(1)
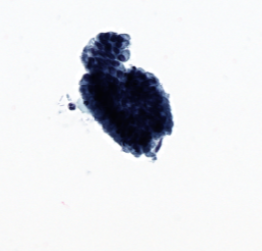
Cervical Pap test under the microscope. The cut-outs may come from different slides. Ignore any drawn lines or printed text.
{"finding": "ASC-US", "category": "epithelial cell abnormality, squamous"}
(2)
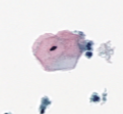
{"finding": "superficial squamous cell(s)", "category": "normal cellular component"}
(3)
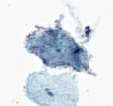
{"finding": "Gardnerella vaginalis", "category": "organism"}
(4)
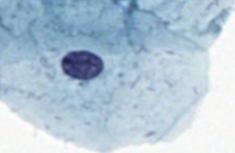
{"finding": "intermediate squamous cell(s)", "category": "normal cellular component"}